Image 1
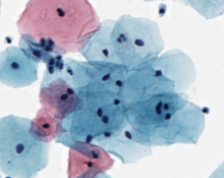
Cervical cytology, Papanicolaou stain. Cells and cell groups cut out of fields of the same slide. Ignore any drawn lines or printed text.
Finding: intermediate squamous cell(s)
Category: normal cellular component
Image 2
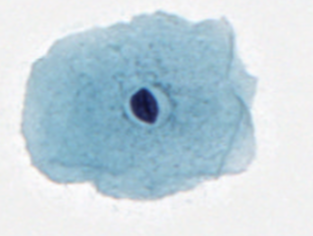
Finding: intermediate squamous cell(s)
Category: normal cellular component
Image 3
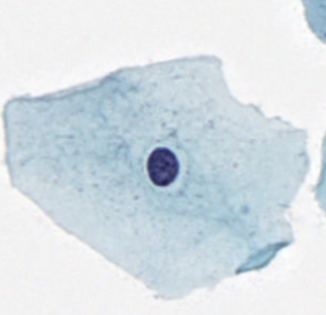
Finding: intermediate squamous cell(s)
Category: normal cellular component
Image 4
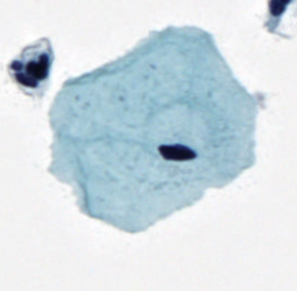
Finding: superficial squamous cell(s)
Category: normal cellular component
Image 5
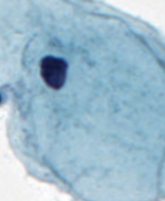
Finding: superficial squamous cell(s)
Category: normal cellular component
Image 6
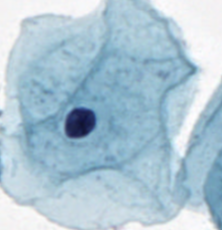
Finding: intermediate squamous cell(s)
Category: normal cellular component
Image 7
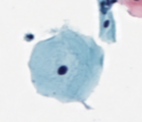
Finding: intermediate squamous cell(s)
Category: normal cellular component
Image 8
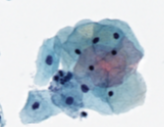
Finding: intermediate squamous cell(s)
Category: normal cellular component